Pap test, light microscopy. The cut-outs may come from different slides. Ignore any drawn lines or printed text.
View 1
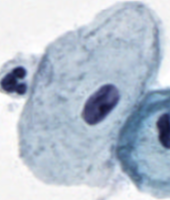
The finding here is intermediate squamous cell(s).
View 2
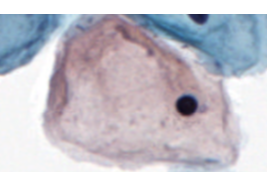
Interpretation: superficial squamous cell(s).
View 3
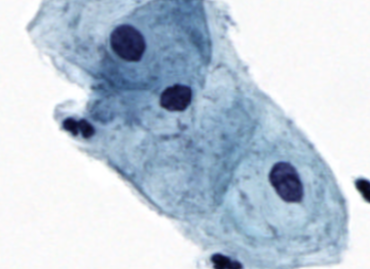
This shows intermediate squamous cell(s).
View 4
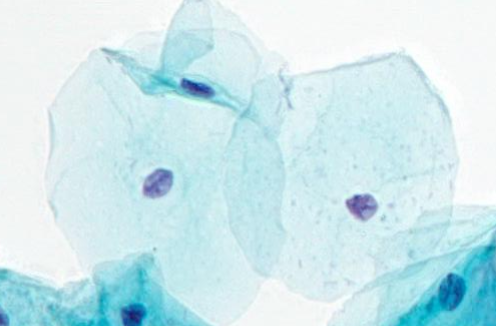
Read as intermediate squamous cell(s).
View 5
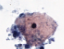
Read as superficial squamous cell(s).
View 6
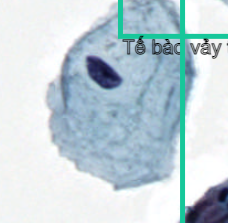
Read as intermediate squamous cell(s).